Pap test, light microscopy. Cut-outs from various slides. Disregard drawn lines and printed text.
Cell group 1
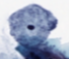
Interpretation: shift in flora suggestive of bacterial vaginosis.
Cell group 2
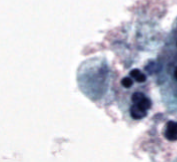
Trichomonas vaginalis. Category: organism.
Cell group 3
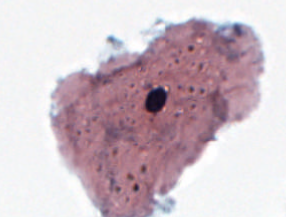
Interpretation: superficial squamous cell(s).